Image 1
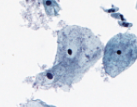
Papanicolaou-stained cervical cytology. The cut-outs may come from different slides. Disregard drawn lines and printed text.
Shift in flora suggestive of bacterial vaginosis.
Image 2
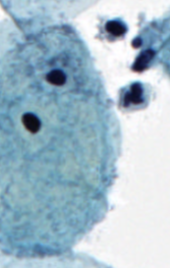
Interpretation: superficial squamous cell(s).
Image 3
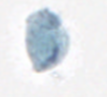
Interpretation: Trichomonas vaginalis.
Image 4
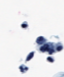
Interpretation: polymorphonuclear neutrophil(s).
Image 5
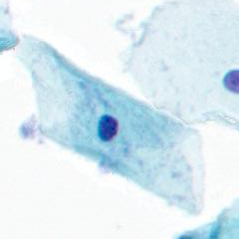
Intermediate squamous cell(s).